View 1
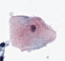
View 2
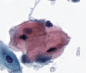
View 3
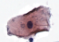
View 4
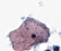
Gynecologic cytology (Pap test).
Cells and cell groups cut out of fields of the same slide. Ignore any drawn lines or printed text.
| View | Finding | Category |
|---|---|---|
| 1 | superficial squamous cell(s) | normal cellular component |
| 2 | superficial squamous cell(s) | normal cellular component |
| 3 | superficial squamous cell(s) | normal cellular component |
| 4 | superficial squamous cell(s) | normal cellular component |